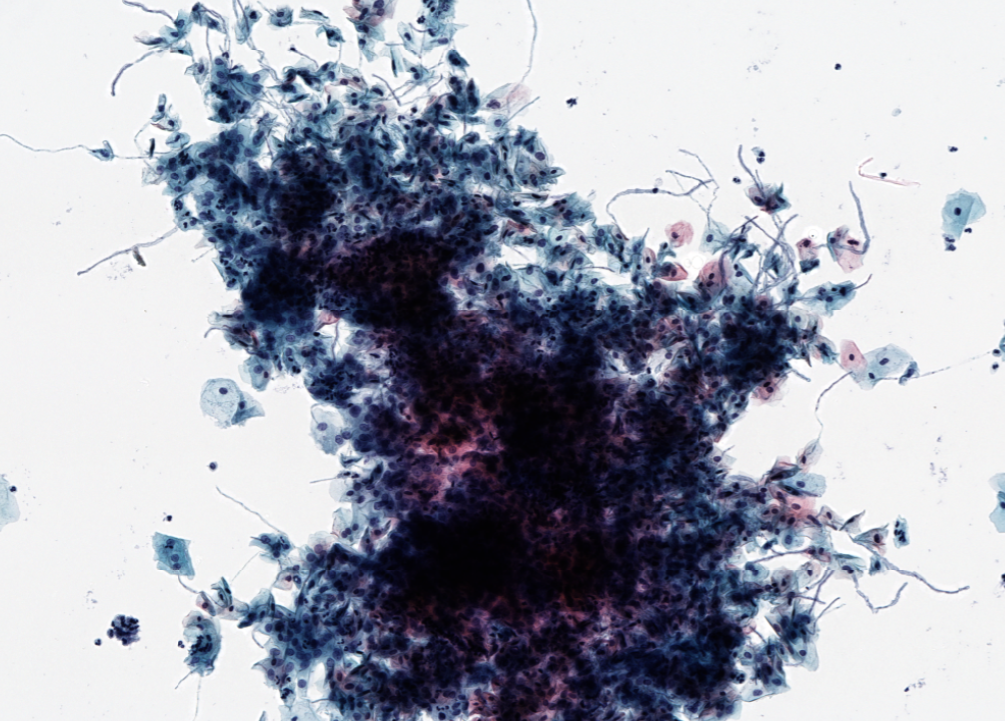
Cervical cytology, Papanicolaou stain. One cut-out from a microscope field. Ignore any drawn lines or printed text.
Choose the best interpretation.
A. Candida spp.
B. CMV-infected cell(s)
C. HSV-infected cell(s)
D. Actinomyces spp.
A. Candida spp.